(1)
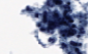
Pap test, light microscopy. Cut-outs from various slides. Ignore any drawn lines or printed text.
Finding: polymorphonuclear neutrophil(s)
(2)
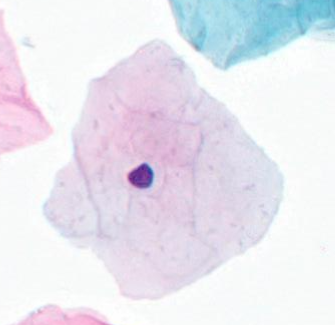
Finding: superficial squamous cell(s)
Category: normal cellular component
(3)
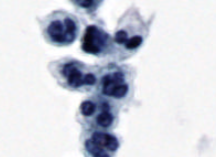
Finding: polymorphonuclear neutrophil(s)
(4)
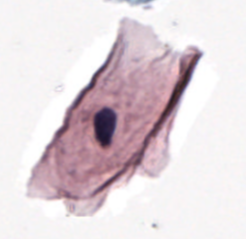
Finding: superficial squamous cell(s)
Category: normal cellular component
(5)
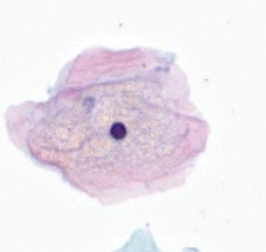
Finding: superficial squamous cell(s)
Category: normal cellular component
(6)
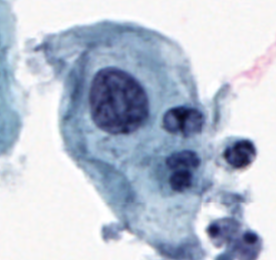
Finding: LSIL
Category: epithelial cell abnormality, squamous
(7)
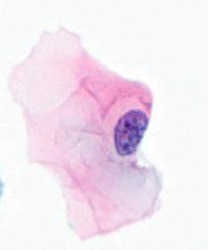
Finding: keratotic change
Category: non-neoplastic finding
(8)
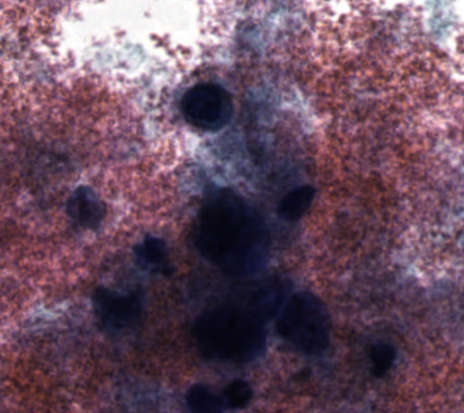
Finding: squamous cell carcinoma (SCC)
Category: epithelial cell abnormality, squamous